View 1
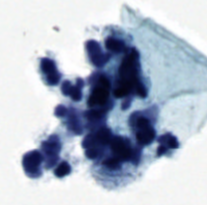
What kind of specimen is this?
Gynecologic cytology (Pap test).
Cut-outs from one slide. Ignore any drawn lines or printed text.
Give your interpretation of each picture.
This shows polymorphonuclear neutrophil(s).
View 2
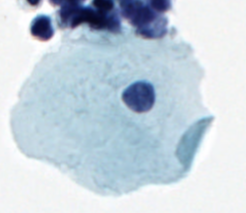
Intermediate squamous cell(s). Category: normal cellular component.
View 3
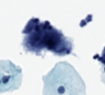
Bacteria morphologically consistent with Actinomyces spp.
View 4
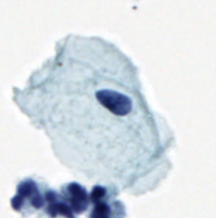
Interpretation: intermediate squamous cell(s).
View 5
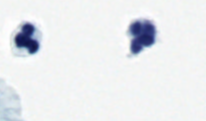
Interpretation: polymorphonuclear neutrophil(s).
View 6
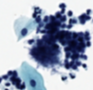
Seen here: bacteria morphologically consistent with Actinomyces spp. (category: organism).